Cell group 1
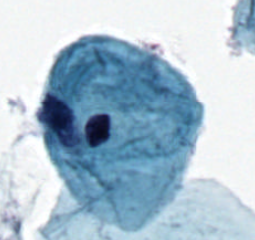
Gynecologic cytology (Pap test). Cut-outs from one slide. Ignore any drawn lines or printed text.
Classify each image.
The finding here is intermediate squamous cell(s).
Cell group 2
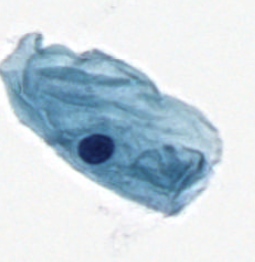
Read as intermediate squamous cell(s).
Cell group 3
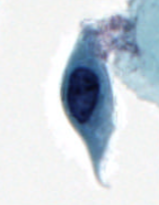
Seen here: squamous metaplasia (category: non-neoplastic finding).
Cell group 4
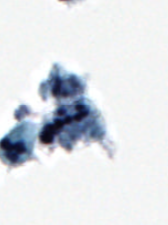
The finding here is polymorphonuclear neutrophil(s).
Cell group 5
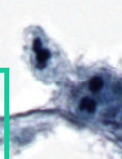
Polymorphonuclear neutrophil(s).
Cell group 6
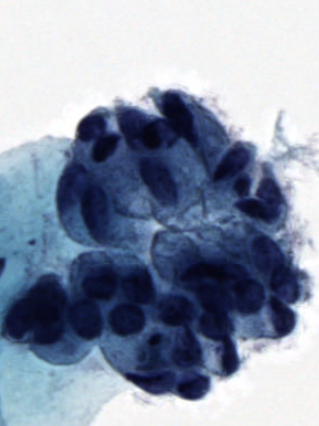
Seen here: endocervical glandular cell(s) (category: normal cellular component).